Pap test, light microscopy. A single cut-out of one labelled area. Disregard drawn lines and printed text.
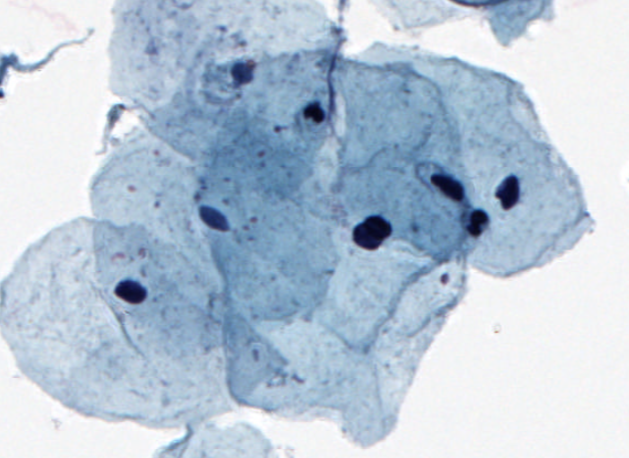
Finding: superficial squamous cell(s)
Category: normal cellular component